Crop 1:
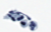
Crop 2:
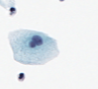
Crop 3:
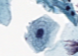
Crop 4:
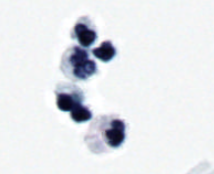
Cervical cytology, Papanicolaou stain.
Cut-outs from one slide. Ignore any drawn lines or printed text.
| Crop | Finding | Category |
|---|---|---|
| 1 | polymorphonuclear neutrophil(s) | - |
| 2 | intermediate squamous cell(s) | normal cellular component |
| 3 | intermediate squamous cell(s) | normal cellular component |
| 4 | polymorphonuclear neutrophil(s) | - |